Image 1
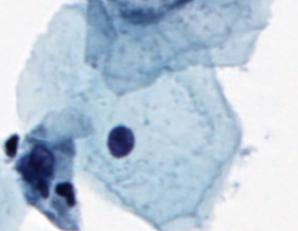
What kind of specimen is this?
Cervical Pap test under the microscope.
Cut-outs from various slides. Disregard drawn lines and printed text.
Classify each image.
Superficial squamous cell(s).
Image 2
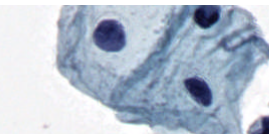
Intermediate squamous cell(s).
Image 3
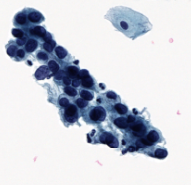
Seen here: high-grade squamous intraepithelial lesion (HSIL) (category: epithelial cell abnormality, squamous).
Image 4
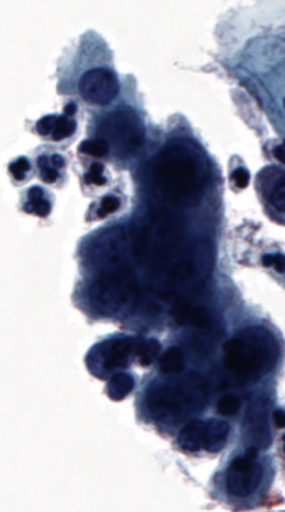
Read as high-grade squamous intraepithelial lesion (HSIL).
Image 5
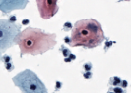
Interpretation: squamous cell(s) with a perinuclear halo.
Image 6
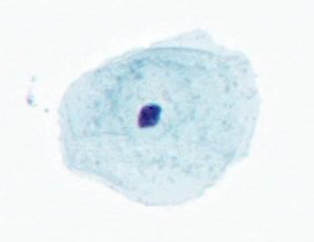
The finding here is superficial squamous cell(s).